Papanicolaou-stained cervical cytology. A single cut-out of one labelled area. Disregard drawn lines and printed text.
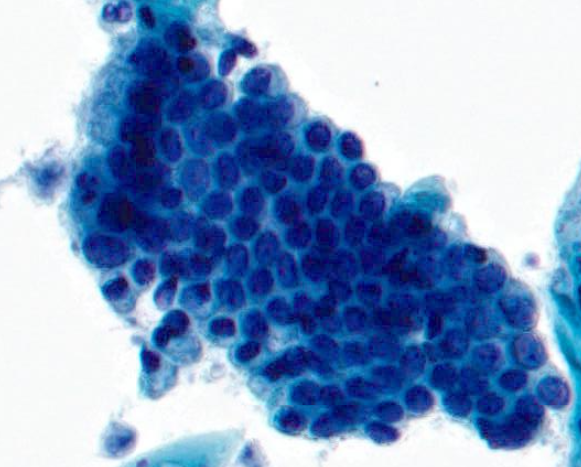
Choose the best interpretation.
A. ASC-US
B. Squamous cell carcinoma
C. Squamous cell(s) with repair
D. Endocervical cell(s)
D. Endocervical cell(s)